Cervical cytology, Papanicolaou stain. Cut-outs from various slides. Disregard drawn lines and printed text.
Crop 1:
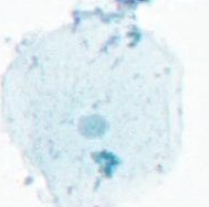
Finding: superficial squamous cell(s)
Category: normal cellular component
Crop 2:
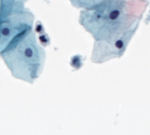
Finding: Trichomonas vaginalis
Category: organism
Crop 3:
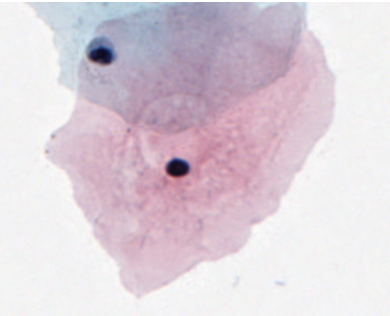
Finding: superficial squamous cell(s)
Category: normal cellular component